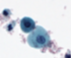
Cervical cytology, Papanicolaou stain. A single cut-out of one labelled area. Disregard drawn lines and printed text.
Read as parabasal cell(s).